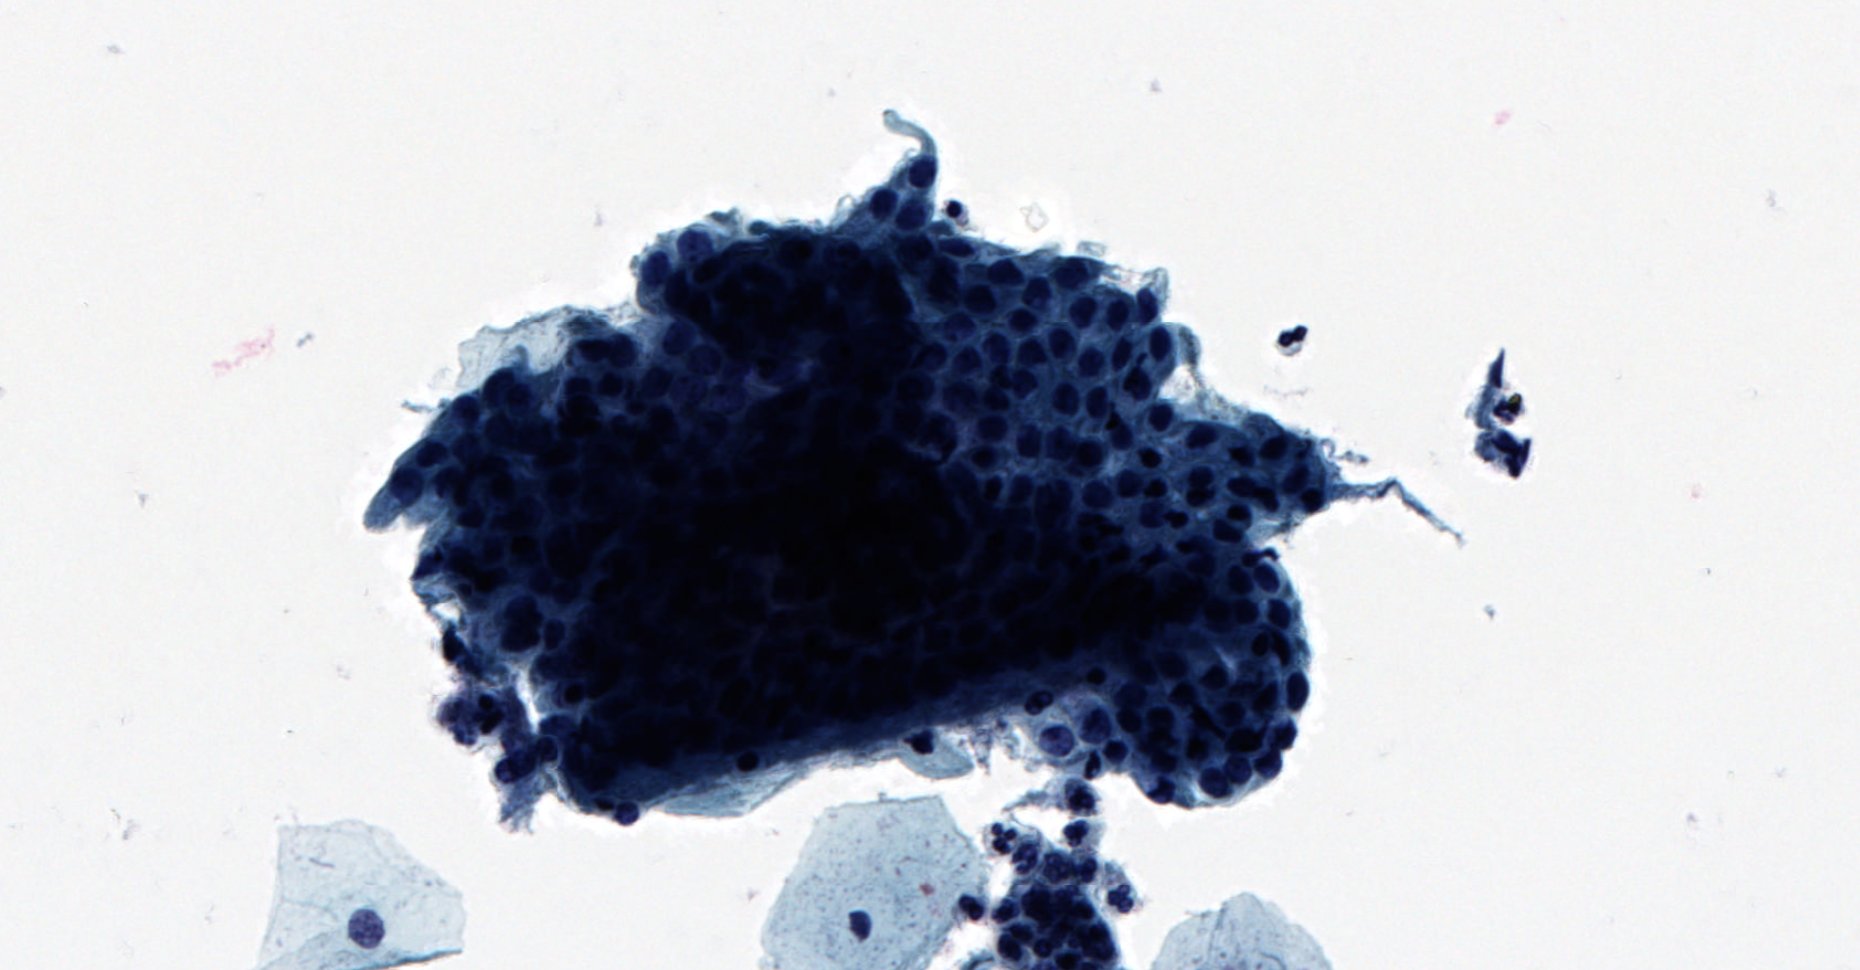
Cervical Pap test under the microscope.
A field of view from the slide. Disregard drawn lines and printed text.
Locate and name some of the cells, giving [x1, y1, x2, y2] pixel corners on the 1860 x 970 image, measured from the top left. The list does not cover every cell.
1. Intermediate squamous cell(s): [247, 840, 507, 970]
2. Endocervical glandular cell(s): [347, 145, 1364, 820]
3. Superficial squamous cell(s): [765, 825, 1018, 970]